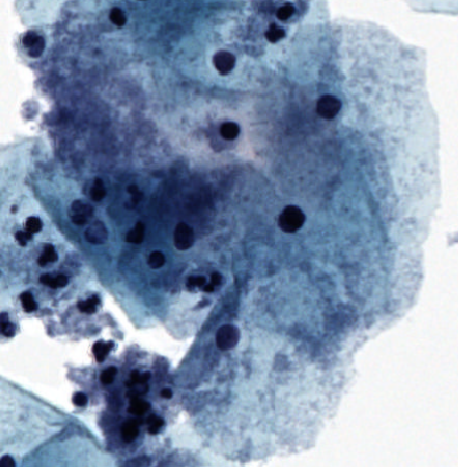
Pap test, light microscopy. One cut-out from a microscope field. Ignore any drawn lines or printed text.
This shows Gardnerella vaginalis (shift in flora suggestive of bacterial vaginosis).